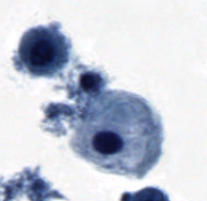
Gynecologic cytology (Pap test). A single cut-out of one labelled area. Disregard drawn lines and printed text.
Seen here: parabasal cell(s) (category: normal cellular component).